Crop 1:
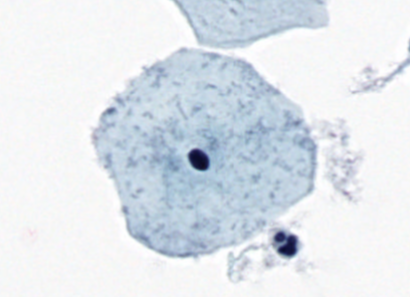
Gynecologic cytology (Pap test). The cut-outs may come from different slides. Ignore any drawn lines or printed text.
Finding: superficial squamous cell(s)
Category: normal cellular component
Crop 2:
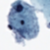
Finding: shift in flora suggestive of bacterial vaginosis
Category: organism
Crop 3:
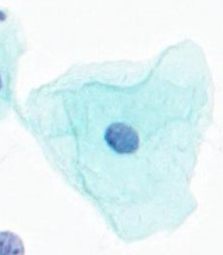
Finding: intermediate squamous cell(s)
Category: normal cellular component